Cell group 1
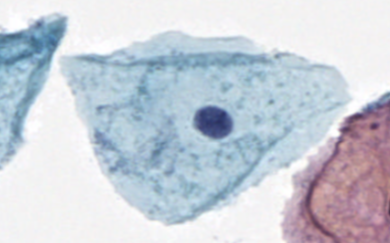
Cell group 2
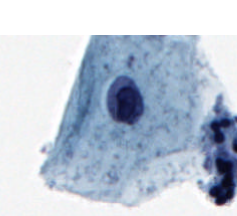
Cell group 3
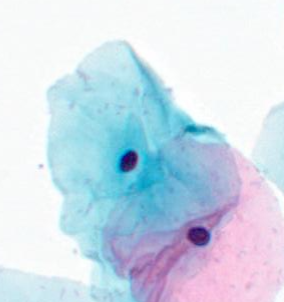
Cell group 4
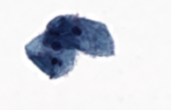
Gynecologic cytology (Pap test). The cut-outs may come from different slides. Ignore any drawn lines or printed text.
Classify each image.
Cell group 1: intermediate squamous cell(s)
Cell group 2: intermediate squamous cell(s)
Cell group 3: superficial squamous cell(s)
Cell group 4: shift in flora suggestive of bacterial vaginosis